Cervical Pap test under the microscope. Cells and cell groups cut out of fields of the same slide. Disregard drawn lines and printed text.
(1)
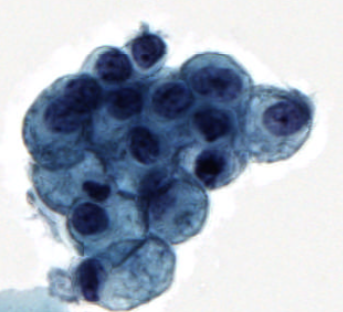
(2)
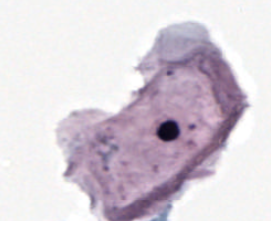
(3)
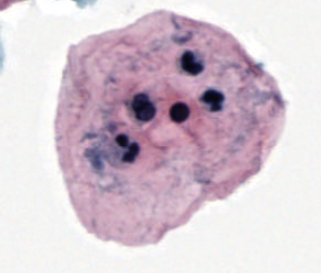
{"image_1": "endocervical cell(s)", "image_2": "superficial squamous cell(s)", "image_3": "superficial squamous cell(s)"}